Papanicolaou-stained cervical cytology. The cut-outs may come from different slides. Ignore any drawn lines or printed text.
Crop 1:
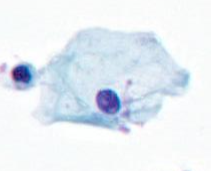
Finding: intermediate squamous cell(s)
Category: normal cellular component
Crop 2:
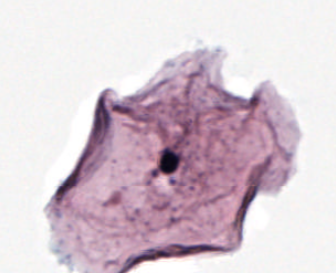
Finding: superficial squamous cell(s)
Category: normal cellular component
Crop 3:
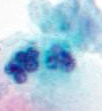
Finding: neutrophil(s)
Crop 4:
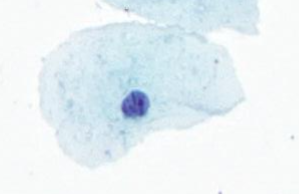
Finding: intermediate squamous cell(s)
Category: normal cellular component
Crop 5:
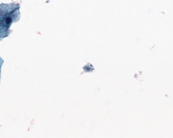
Finding: Trichomonas vaginalis
Category: organism
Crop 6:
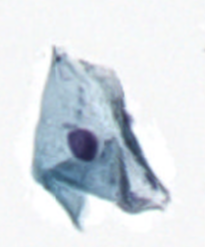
Finding: superficial squamous cell(s)
Category: normal cellular component